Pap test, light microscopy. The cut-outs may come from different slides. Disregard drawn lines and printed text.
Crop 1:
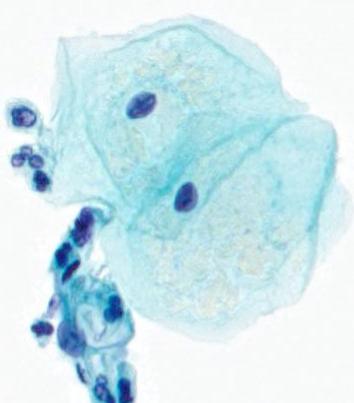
Finding: intermediate squamous cell(s)
Category: normal cellular component
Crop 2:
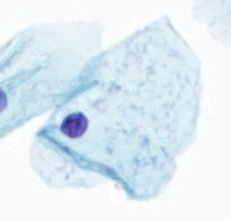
Finding: low-grade squamous intraepithelial lesion (LSIL)
Category: epithelial cell abnormality, squamous
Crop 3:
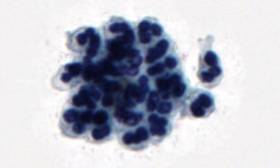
Finding: polymorphonuclear neutrophil(s)
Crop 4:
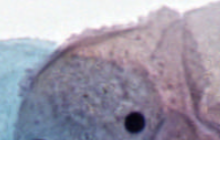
Finding: superficial squamous cell(s)
Category: normal cellular component